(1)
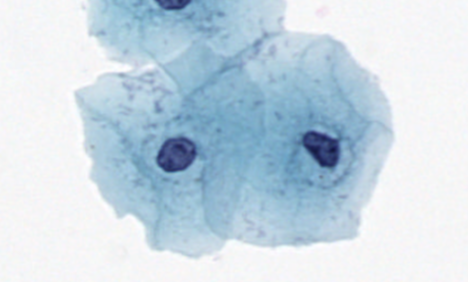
Cervical Pap test under the microscope.
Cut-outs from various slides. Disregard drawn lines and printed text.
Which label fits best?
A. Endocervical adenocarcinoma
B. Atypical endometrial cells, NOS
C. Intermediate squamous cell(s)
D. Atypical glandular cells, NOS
C. Intermediate squamous cell(s)
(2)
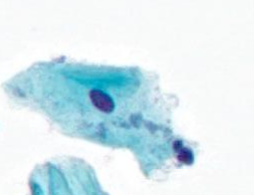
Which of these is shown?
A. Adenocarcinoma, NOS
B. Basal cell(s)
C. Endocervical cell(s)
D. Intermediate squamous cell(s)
D. Intermediate squamous cell(s)